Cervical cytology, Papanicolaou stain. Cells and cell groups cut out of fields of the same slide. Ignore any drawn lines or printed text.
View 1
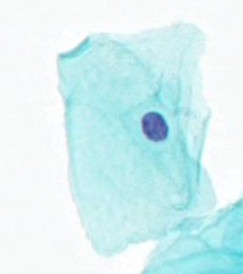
Seen here: intermediate squamous cell(s) (category: normal cellular component).
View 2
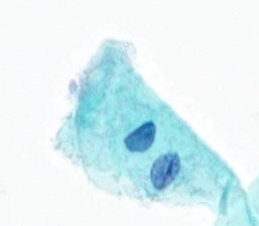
The finding here is intermediate squamous cell(s).
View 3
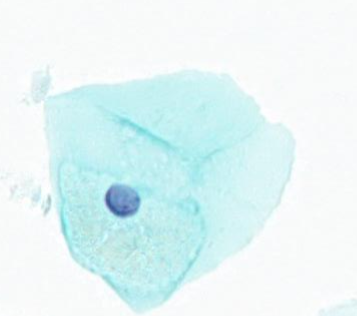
Read as intermediate squamous cell(s).
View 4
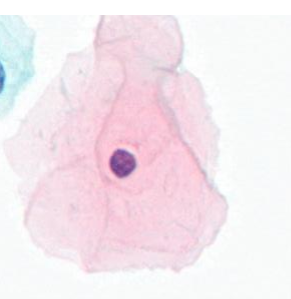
Interpretation: superficial squamous cell(s).
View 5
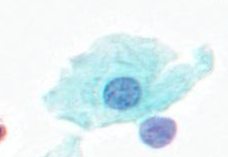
Intermediate squamous cell(s).